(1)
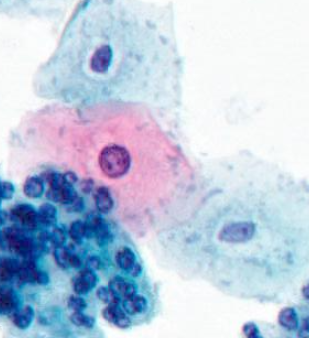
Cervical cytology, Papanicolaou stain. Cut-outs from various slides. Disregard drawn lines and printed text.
Interpretation: intermediate squamous cell(s).
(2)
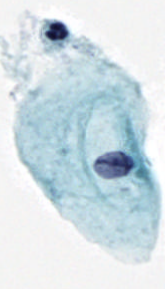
Intermediate squamous cell(s). Category: normal cellular component.